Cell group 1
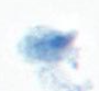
Pap test, light microscopy.
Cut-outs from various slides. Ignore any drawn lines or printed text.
Read as Trichomonas vaginalis.
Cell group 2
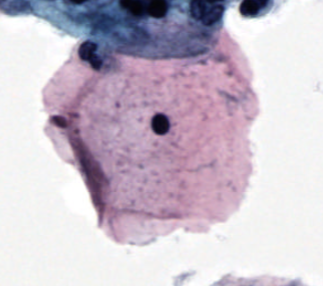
The finding here is superficial squamous cell(s).
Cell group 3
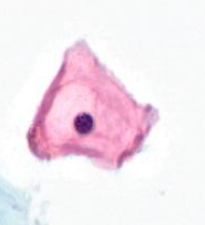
The finding here is superficial squamous cell(s).
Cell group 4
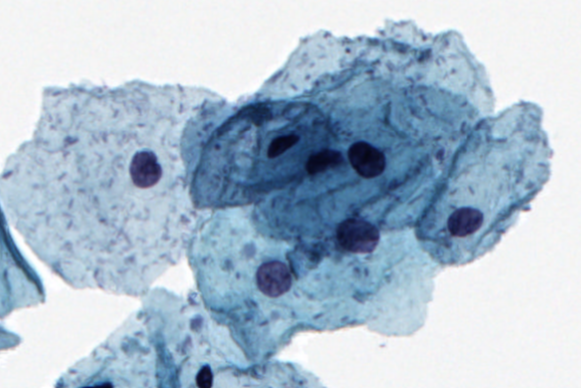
Intermediate squamous cell(s). Category: normal cellular component.
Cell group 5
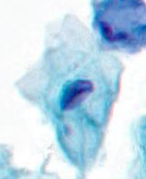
Seen here: intermediate squamous cell(s) (category: normal cellular component).